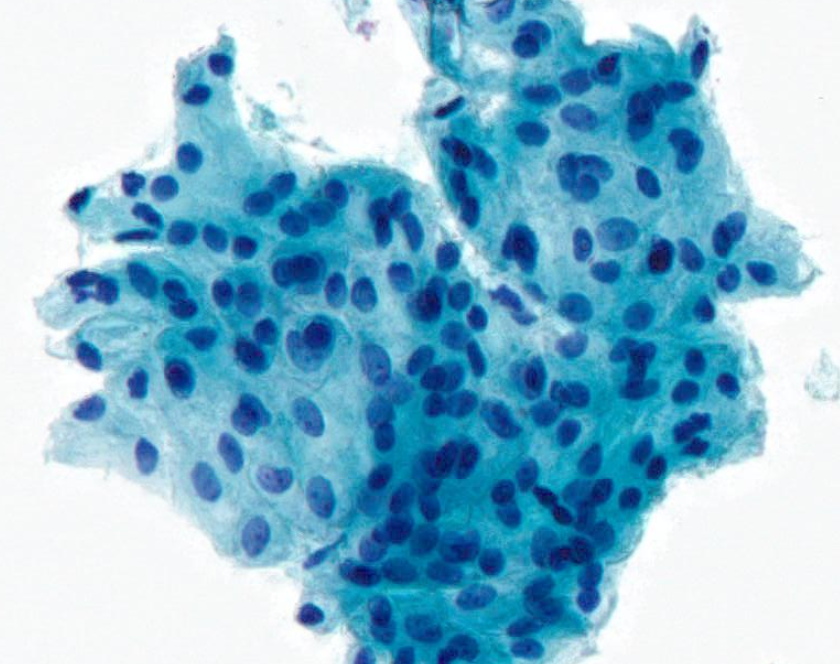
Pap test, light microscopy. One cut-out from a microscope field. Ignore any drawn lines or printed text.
The finding here is squamous metaplasia.